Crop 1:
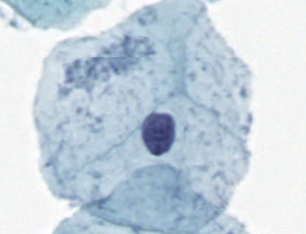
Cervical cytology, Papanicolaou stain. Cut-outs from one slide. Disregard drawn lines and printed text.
The finding here is intermediate squamous cell(s).
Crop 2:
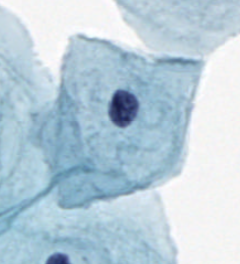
Read as intermediate squamous cell(s).
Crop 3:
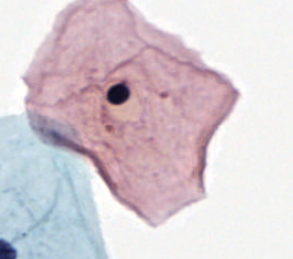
Superficial squamous cell(s). Category: normal cellular component.
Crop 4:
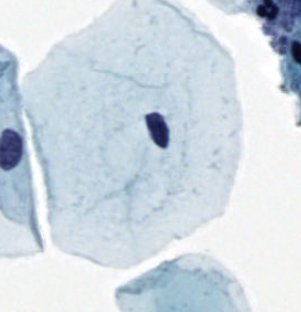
Superficial squamous cell(s).